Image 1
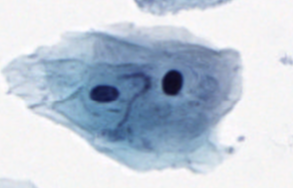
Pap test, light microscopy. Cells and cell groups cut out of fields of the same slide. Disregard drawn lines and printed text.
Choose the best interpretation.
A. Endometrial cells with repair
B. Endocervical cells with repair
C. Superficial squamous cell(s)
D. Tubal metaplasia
C. Superficial squamous cell(s)
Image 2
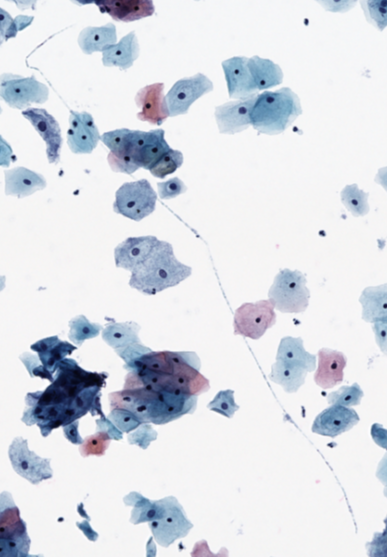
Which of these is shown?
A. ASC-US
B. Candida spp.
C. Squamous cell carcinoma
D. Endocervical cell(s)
B. Candida spp.